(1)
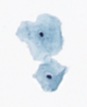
Gynecologic cytology (Pap test).
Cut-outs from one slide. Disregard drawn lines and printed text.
This shows superficial squamous cell(s).
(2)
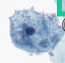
Read as shift in flora suggestive of bacterial vaginosis.
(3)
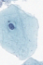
Superficial squamous cell(s).
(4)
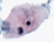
Seen here: superficial squamous cell(s) (category: normal cellular component).
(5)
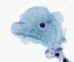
Superficial squamous cell(s). Category: normal cellular component.
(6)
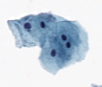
Seen here: intermediate squamous cell(s) (category: normal cellular component).